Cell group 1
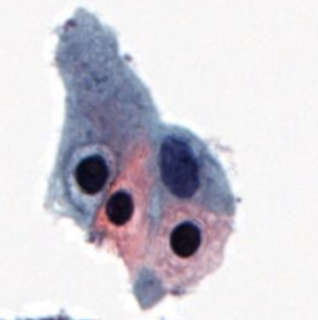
Pap test, light microscopy.
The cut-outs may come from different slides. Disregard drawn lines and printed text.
ASC-H. Category: epithelial cell abnormality, squamous.
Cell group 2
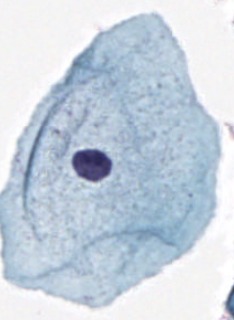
Interpretation: intermediate squamous cell(s).
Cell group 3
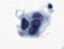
HSIL.